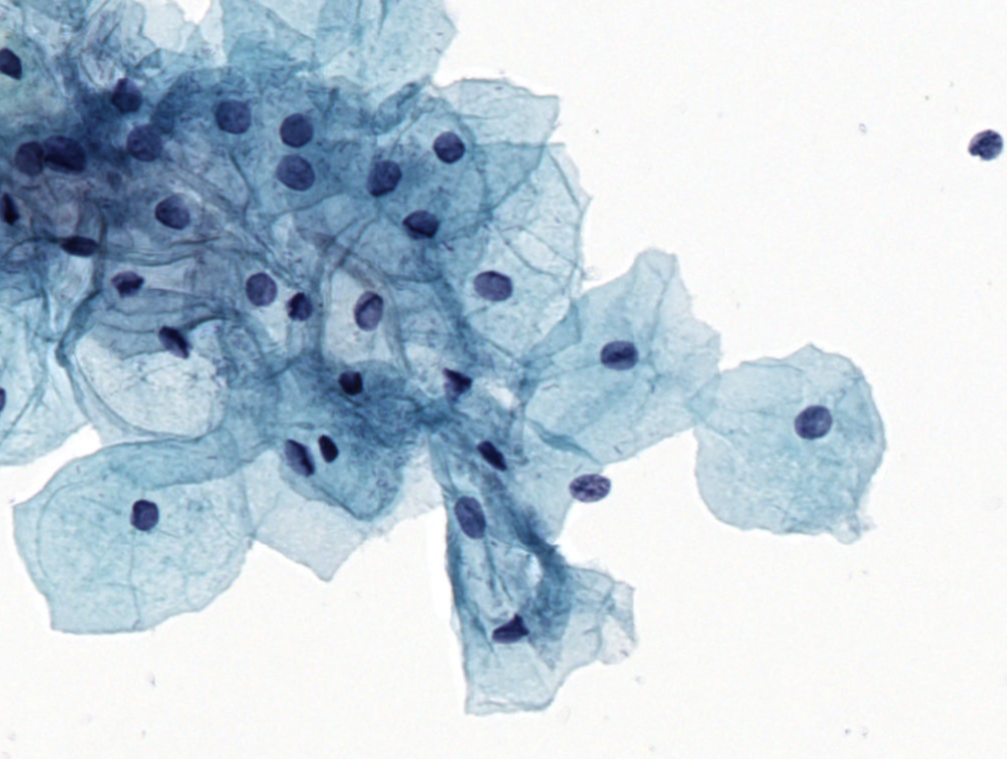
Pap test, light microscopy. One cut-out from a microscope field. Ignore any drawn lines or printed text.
Read as intermediate squamous cell(s).